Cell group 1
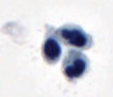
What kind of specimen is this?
Papanicolaou-stained cervical cytology.
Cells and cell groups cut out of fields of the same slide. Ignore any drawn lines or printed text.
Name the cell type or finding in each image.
This shows polymorphonuclear neutrophil(s).
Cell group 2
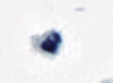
Interpretation: polymorphonuclear neutrophil(s).
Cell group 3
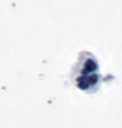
This shows polymorphonuclear neutrophil(s).
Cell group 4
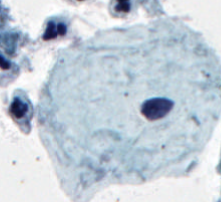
Intermediate squamous cell(s).
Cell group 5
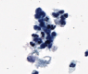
Polymorphonuclear neutrophil(s).